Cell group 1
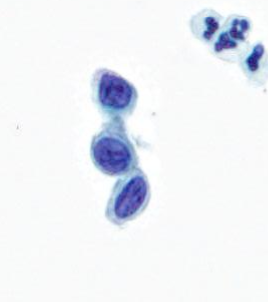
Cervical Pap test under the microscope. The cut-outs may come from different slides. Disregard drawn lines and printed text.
Finding: HSIL
Category: epithelial cell abnormality, squamous
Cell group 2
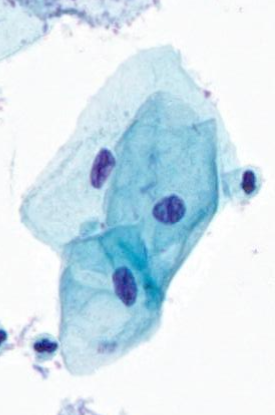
Finding: intermediate squamous cell(s)
Category: normal cellular component
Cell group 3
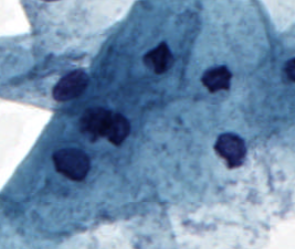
Finding: superficial squamous cell(s)
Category: normal cellular component